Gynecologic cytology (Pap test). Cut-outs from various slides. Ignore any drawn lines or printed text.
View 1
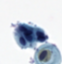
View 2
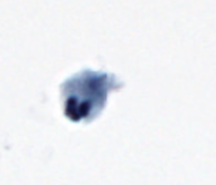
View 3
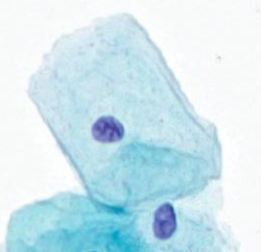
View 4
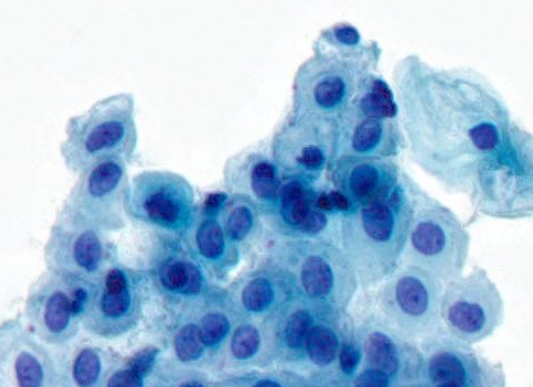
View 1: atypical squamous cells, cannot exclude HSIL (ASC-H)
View 2: Trichomonas vaginalis
View 3: intermediate squamous cell(s)
View 4: squamous metaplasia